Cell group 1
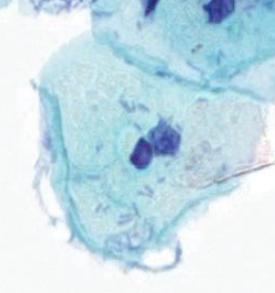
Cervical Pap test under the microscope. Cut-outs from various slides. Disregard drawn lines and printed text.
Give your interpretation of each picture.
Intermediate squamous cell(s). Category: normal cellular component.
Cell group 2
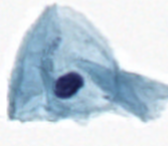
Intermediate squamous cell(s). Category: normal cellular component.
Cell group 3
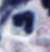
Polymorphonuclear neutrophil(s).
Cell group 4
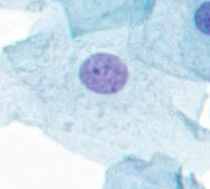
Read as intermediate squamous cell(s).
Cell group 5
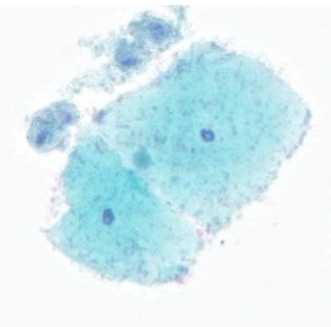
Superficial squamous cell(s). Category: normal cellular component.
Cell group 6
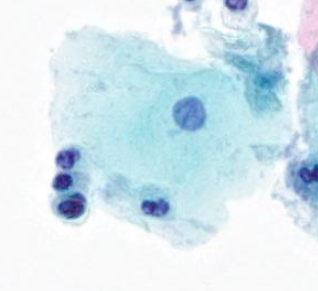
Seen here: intermediate squamous cell(s) (category: normal cellular component).